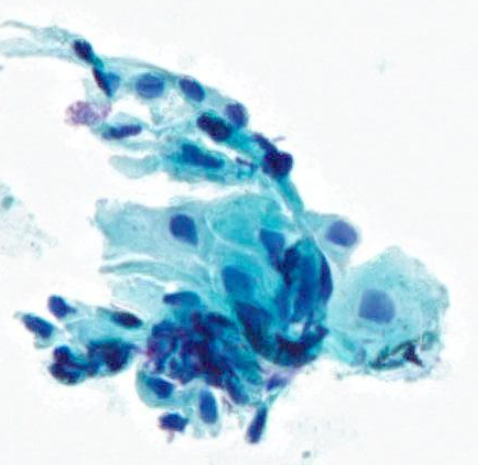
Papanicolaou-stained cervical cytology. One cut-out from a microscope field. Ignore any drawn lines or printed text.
The finding here is squamous metaplasia.